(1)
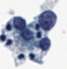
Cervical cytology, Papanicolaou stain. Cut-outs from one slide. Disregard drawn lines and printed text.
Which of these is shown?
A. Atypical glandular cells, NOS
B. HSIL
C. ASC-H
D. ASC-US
B. HSIL
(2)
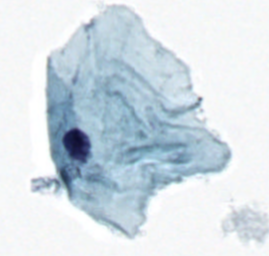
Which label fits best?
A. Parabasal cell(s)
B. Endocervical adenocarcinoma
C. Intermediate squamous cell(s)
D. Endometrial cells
C. Intermediate squamous cell(s)
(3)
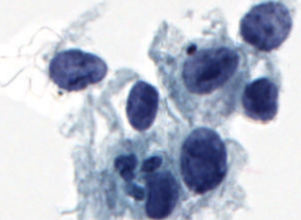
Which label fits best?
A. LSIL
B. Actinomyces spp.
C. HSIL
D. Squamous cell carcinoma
C. HSIL